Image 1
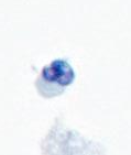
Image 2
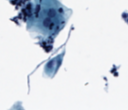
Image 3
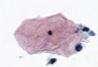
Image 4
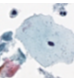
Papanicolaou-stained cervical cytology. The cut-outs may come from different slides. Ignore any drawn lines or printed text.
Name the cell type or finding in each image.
Image 1: polymorphonuclear neutrophil(s)
Image 2: Candida spp.
Image 3: superficial squamous cell(s)
Image 4: superficial squamous cell(s)